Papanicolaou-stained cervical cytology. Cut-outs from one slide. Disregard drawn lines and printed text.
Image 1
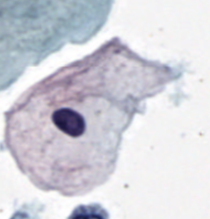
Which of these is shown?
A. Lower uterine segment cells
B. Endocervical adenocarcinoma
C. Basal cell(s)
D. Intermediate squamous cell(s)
D. Intermediate squamous cell(s)
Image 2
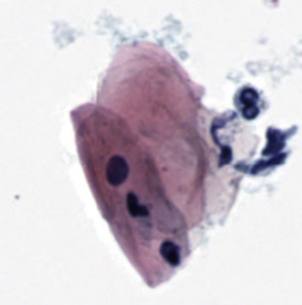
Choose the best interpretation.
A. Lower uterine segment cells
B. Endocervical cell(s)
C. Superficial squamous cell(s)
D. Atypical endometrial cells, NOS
C. Superficial squamous cell(s)
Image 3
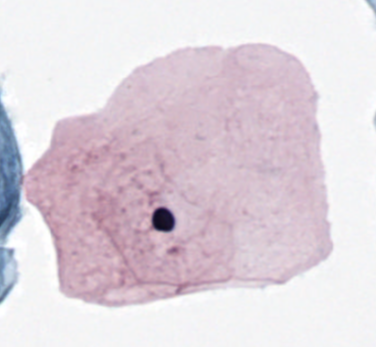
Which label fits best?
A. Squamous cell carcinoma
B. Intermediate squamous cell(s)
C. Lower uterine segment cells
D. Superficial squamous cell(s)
D. Superficial squamous cell(s)